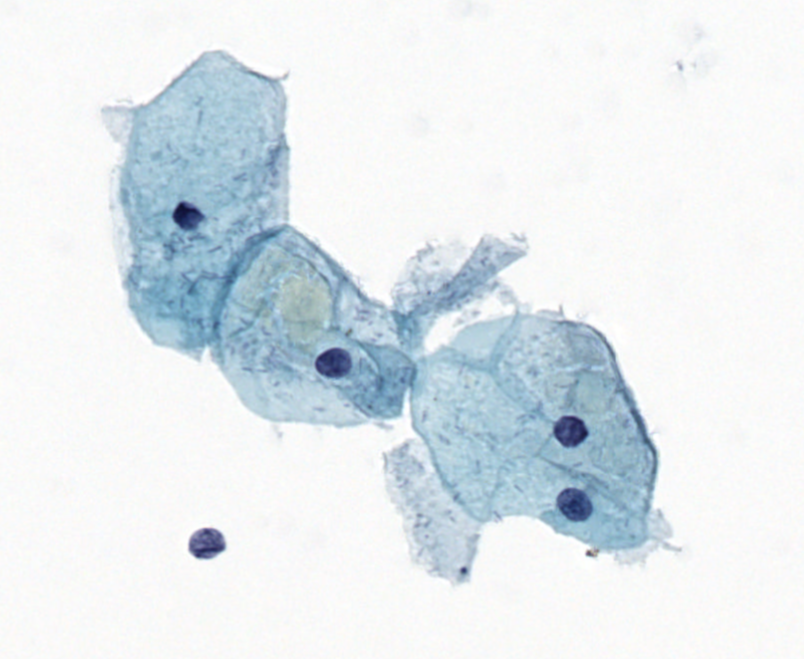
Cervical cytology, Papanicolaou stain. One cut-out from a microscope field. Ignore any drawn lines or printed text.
{"finding": "Gardnerella vaginalis", "category": "organism"}